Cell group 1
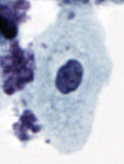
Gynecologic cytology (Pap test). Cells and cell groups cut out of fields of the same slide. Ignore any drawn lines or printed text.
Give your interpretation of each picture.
Read as intermediate squamous cell(s).
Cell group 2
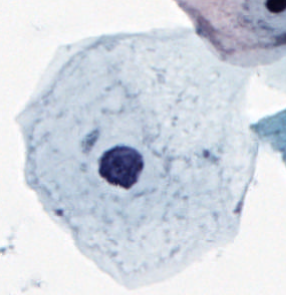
Interpretation: intermediate squamous cell(s).
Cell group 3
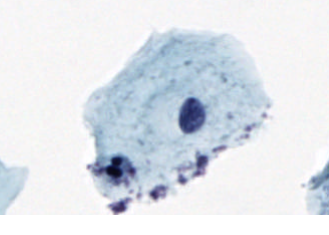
This shows intermediate squamous cell(s).
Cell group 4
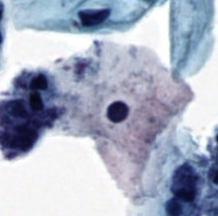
Squamous cell(s) with a perinuclear halo.
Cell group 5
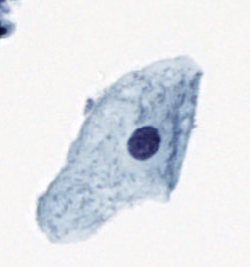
Seen here: intermediate squamous cell(s) (category: normal cellular component).
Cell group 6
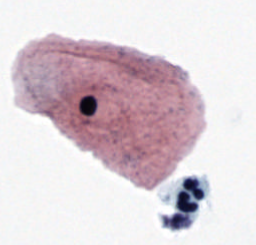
Interpretation: superficial squamous cell(s).
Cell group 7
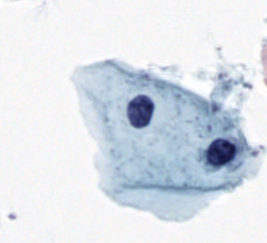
Read as intermediate squamous cell(s).
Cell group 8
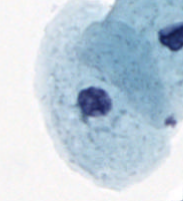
Interpretation: intermediate squamous cell(s).